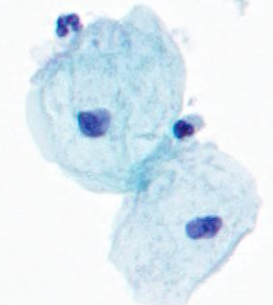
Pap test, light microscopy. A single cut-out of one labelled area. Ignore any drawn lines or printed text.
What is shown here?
Seen here: intermediate squamous cell(s) (category: normal cellular component).